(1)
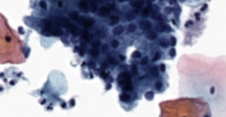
Gynecologic cytology (Pap test).
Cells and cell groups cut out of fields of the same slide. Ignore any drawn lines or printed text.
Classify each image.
Endocervical glandular cell(s). Category: normal cellular component.
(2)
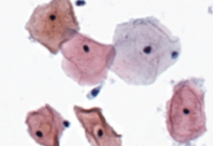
Superficial squamous cell(s).
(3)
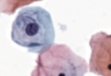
Low-grade squamous intraepithelial lesion (LSIL).
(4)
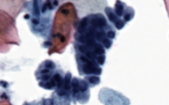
Seen here: endocervical glandular cell(s) (category: normal cellular component).
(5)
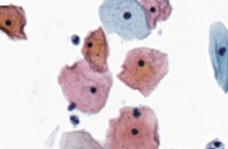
Read as superficial squamous cell(s).